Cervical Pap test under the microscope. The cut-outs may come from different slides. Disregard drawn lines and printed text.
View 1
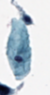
Finding: intermediate squamous cell(s)
Category: normal cellular component
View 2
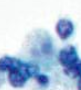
Finding: Trichomonas vaginalis
Category: organism
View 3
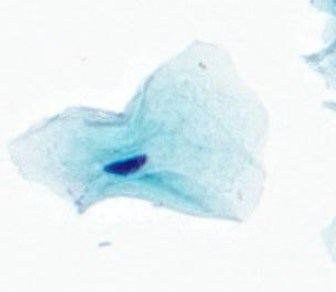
Finding: superficial squamous cell(s)
Category: normal cellular component
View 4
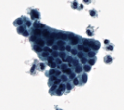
Finding: endocervical cell(s)
Category: normal cellular component